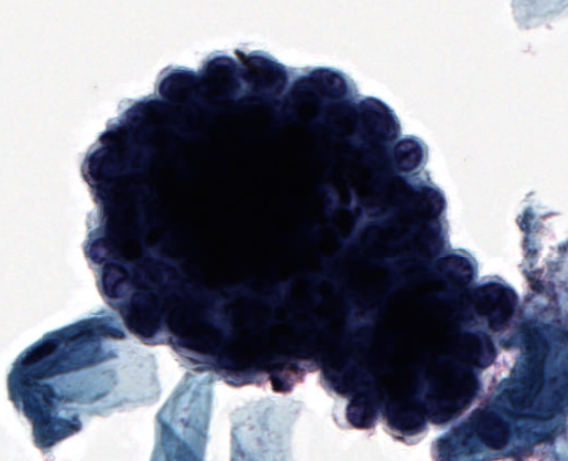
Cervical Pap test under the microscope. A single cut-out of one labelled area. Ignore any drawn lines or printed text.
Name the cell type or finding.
Endometrial cells.